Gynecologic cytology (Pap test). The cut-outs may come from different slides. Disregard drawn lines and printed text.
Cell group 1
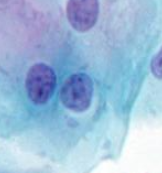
This shows intermediate squamous cell(s).
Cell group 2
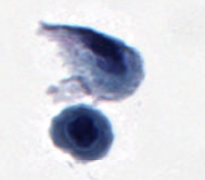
The finding here is parabasal cell(s).
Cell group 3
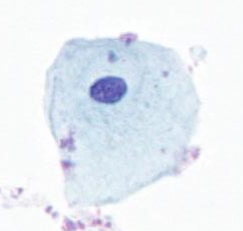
This shows intermediate squamous cell(s).
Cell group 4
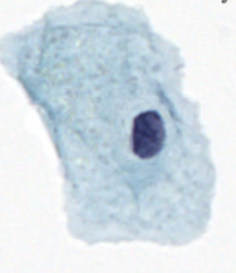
Interpretation: intermediate squamous cell(s).
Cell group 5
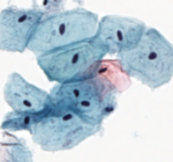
This shows superficial squamous cell(s).
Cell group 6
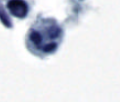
This shows polymorphonuclear neutrophil(s).